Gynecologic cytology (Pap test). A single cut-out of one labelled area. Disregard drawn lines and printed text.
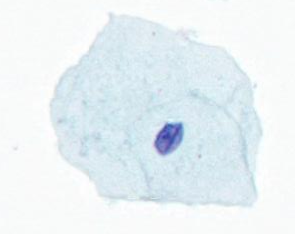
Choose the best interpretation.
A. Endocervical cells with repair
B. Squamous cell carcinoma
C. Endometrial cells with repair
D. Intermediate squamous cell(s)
D. Intermediate squamous cell(s)